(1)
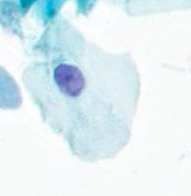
Cervical Pap test under the microscope.
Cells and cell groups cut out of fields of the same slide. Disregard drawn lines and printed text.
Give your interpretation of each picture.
Seen here: intermediate squamous cell(s) (category: normal cellular component).
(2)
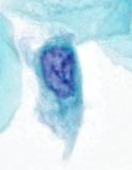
Read as low-grade squamous intraepithelial lesion (LSIL).